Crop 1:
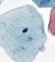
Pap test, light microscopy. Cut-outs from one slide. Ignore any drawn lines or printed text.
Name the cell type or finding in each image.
This shows intermediate squamous cell(s).
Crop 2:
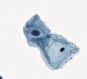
Intermediate squamous cell(s). Category: normal cellular component.
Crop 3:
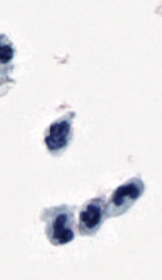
This shows polymorphonuclear neutrophil(s).
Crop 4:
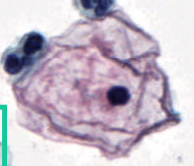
Superficial squamous cell(s). Category: normal cellular component.
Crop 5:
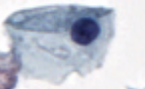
This shows intermediate squamous cell(s).